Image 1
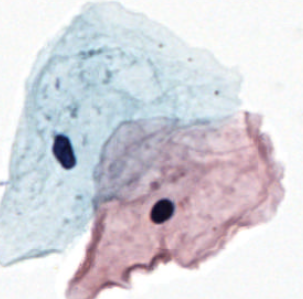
Pap test, light microscopy.
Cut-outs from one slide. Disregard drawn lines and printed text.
Finding: superficial squamous cell(s)
Category: normal cellular component
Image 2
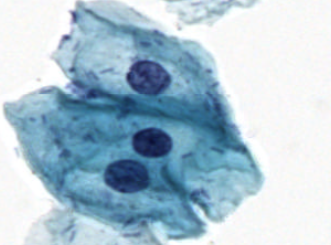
Finding: atypical squamous cells of undetermined significance (ASC-US)
Category: epithelial cell abnormality, squamous
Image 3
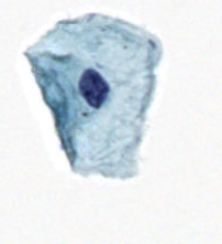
Finding: intermediate squamous cell(s)
Category: normal cellular component
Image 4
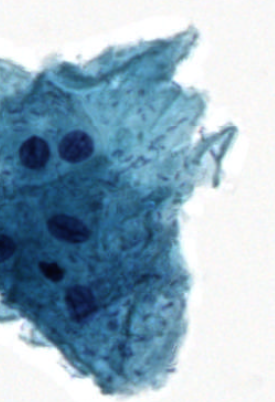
Finding: intermediate squamous cell(s)
Category: normal cellular component